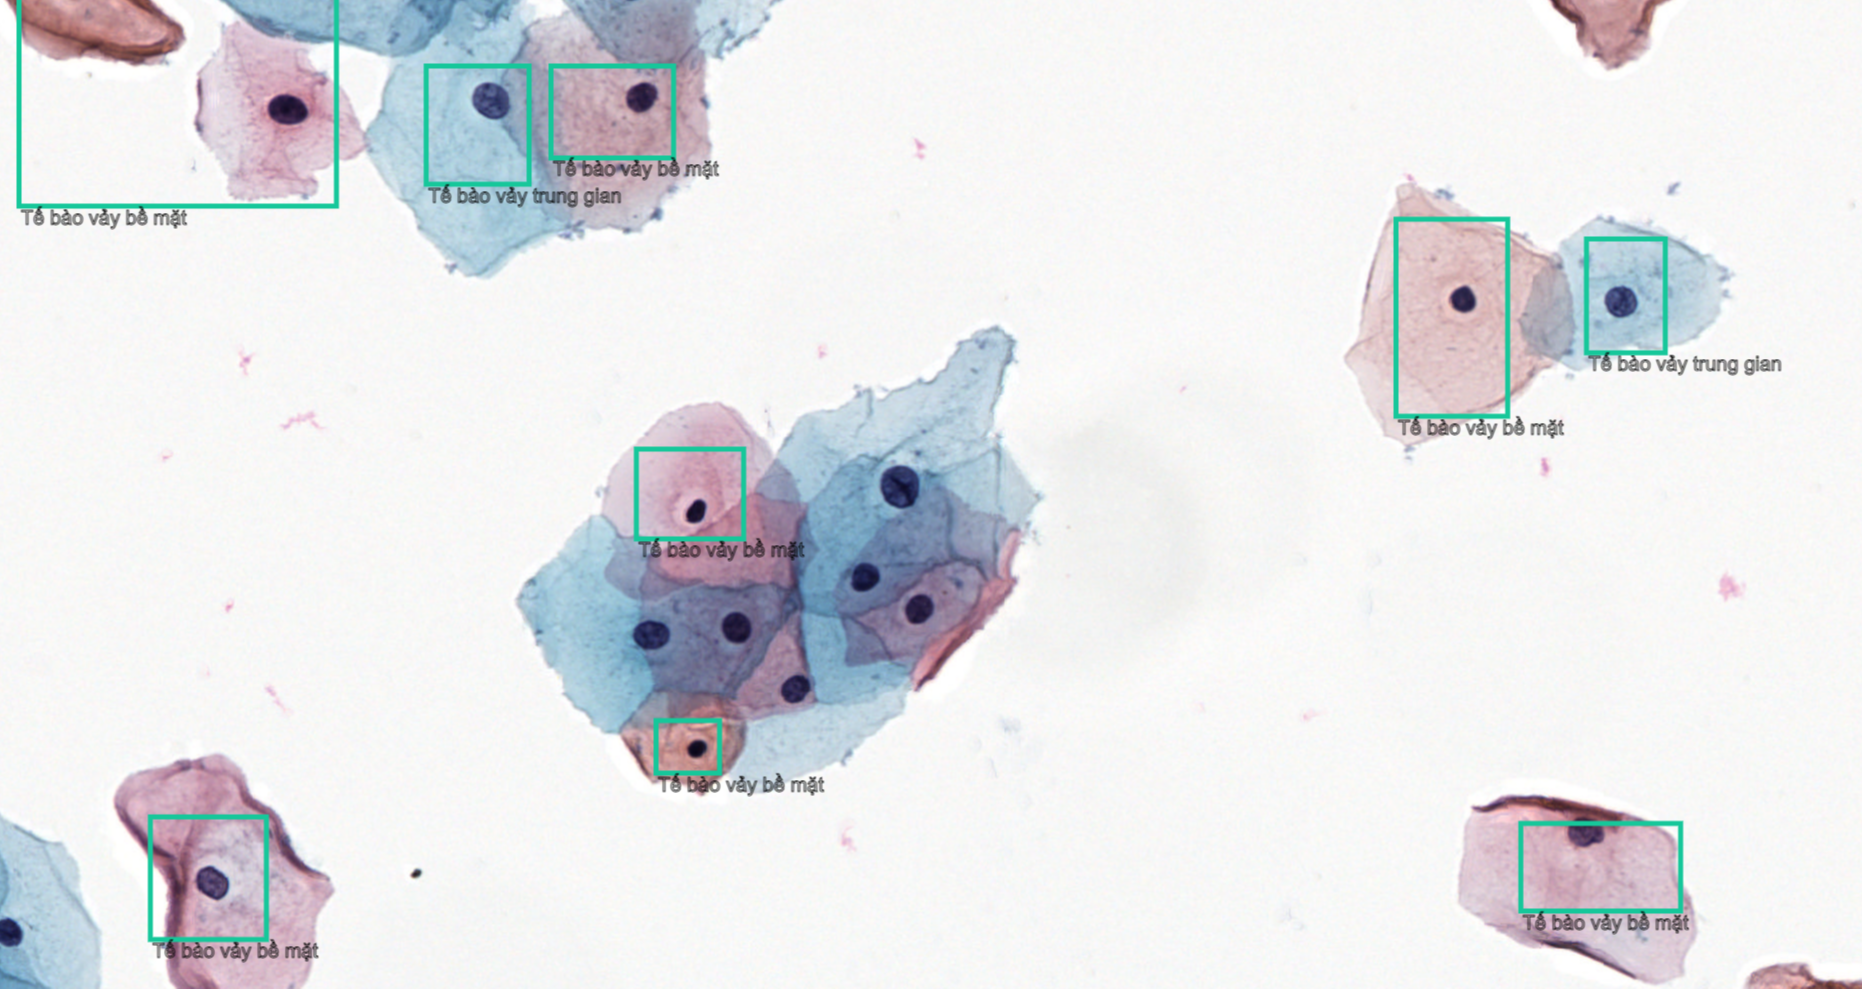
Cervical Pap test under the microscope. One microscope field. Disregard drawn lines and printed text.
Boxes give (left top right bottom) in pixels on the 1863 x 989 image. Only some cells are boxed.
1. Superficial squamous cell(s): (79 736 368 986)
2. Superficial squamous cell(s): (164 3 385 244)
3. Superficial squamous cell(s): (573 373 805 616)
4. Superficial squamous cell(s): (1427 756 1729 982)
5. Intermediate squamous cell(s): (1539 180 1745 397)